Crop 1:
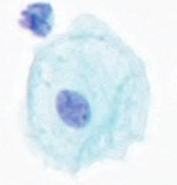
Cervical cytology, Papanicolaou stain.
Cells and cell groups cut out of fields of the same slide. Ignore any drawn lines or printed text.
Read as parabasal cell(s).
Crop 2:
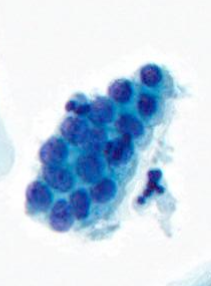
Endocervical glandular cell(s). Category: normal cellular component.
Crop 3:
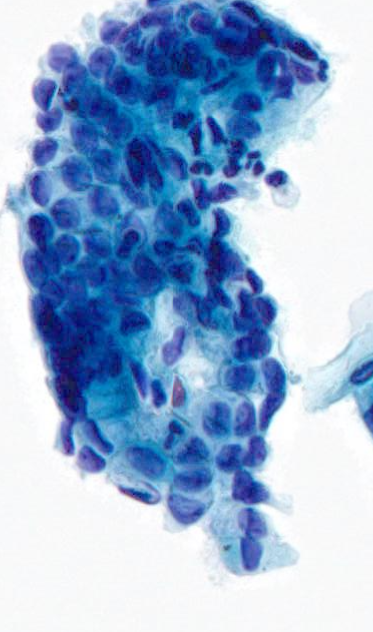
Endocervical glandular cell(s). Category: normal cellular component.
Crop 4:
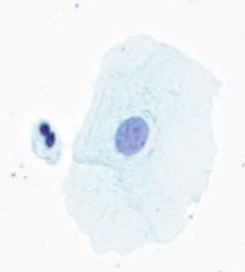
Seen here: intermediate squamous cell(s) (category: normal cellular component).